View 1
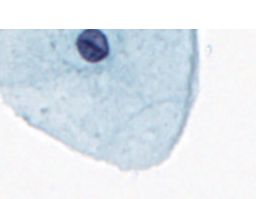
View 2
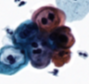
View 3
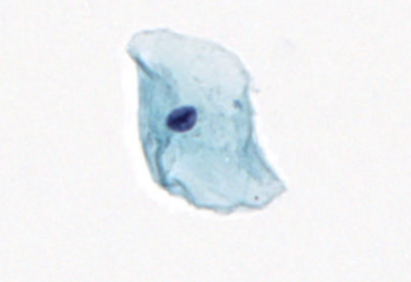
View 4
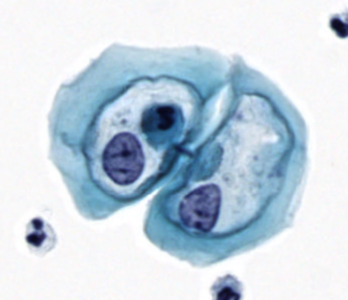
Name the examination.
Papanicolaou-stained cervical cytology.
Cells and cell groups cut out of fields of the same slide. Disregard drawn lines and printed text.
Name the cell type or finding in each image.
View 1: intermediate squamous cell(s)
View 2: LSIL
View 3: intermediate squamous cell(s)
View 4: LSIL